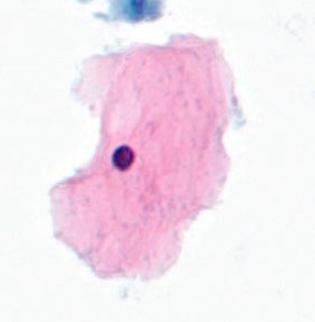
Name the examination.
Pap test, light microscopy.
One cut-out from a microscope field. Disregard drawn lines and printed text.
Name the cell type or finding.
Seen here: superficial squamous cell(s) (category: normal cellular component).